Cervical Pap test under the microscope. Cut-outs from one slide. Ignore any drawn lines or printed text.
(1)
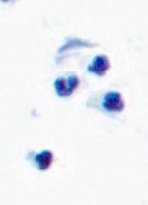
This shows polymorphonuclear neutrophil(s).
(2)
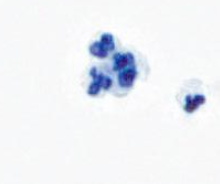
Read as polymorphonuclear neutrophil(s).
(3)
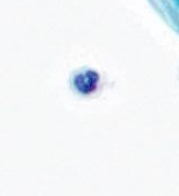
Polymorphonuclear neutrophil(s).
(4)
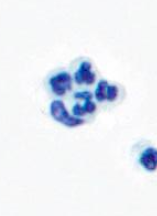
Read as polymorphonuclear neutrophil(s).
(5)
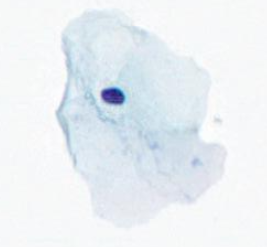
Seen here: superficial squamous cell(s) (category: normal cellular component).